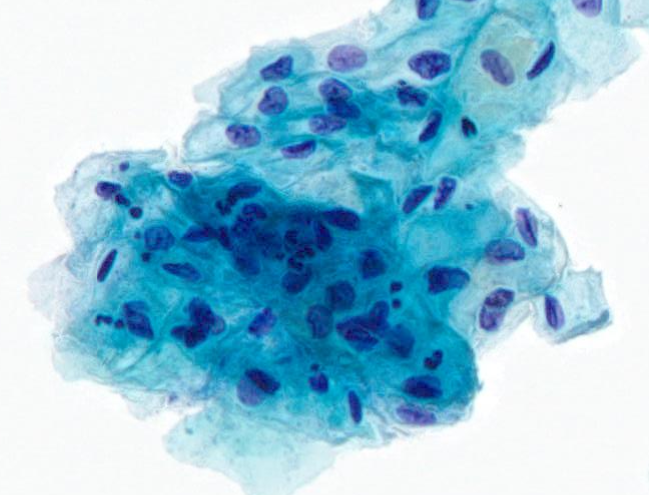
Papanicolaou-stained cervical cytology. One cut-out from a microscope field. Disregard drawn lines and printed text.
ASC-US. Category: epithelial cell abnormality, squamous.